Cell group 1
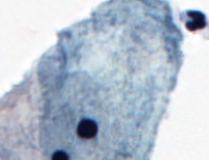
Gynecologic cytology (Pap test).
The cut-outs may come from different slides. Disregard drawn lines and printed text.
Finding: superficial squamous cell(s)
Category: normal cellular component
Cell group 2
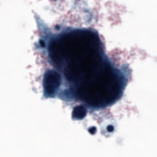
Finding: cellular changes consistent with herpes simplex virus
Category: organism
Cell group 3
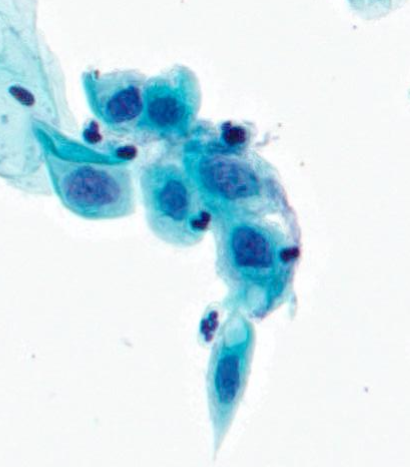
Finding: ASC-H
Category: epithelial cell abnormality, squamous
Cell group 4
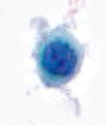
Finding: high-grade squamous intraepithelial lesion (HSIL)
Category: epithelial cell abnormality, squamous